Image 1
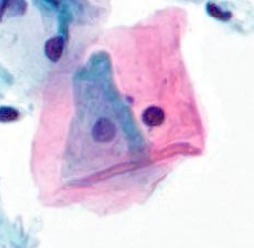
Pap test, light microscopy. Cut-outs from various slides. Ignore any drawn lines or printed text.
The finding here is superficial squamous cell(s).
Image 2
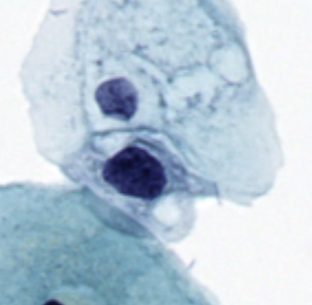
The finding here is ASC-H.
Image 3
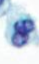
Polymorphonuclear neutrophil(s).
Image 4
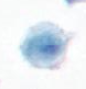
This shows Trichomonas vaginalis.
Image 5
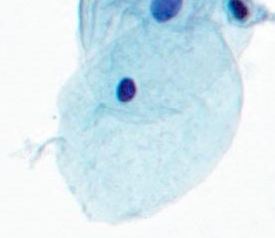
Superficial squamous cell(s). Category: normal cellular component.